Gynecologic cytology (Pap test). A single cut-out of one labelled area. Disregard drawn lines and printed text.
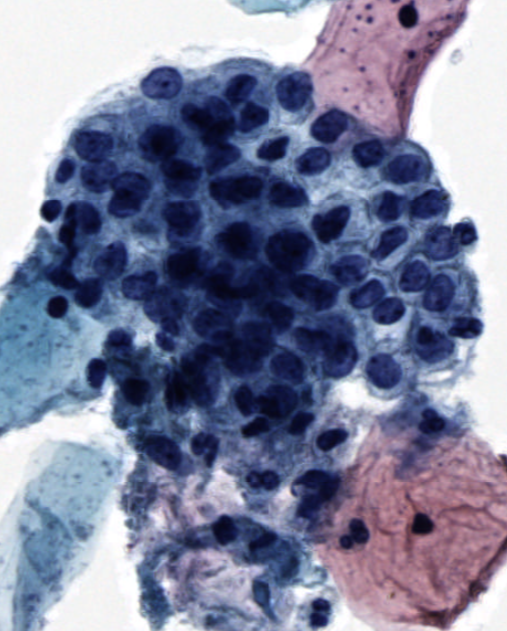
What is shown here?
This shows endocervical cell(s).